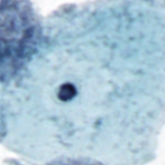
Cervical cytology, Papanicolaou stain.
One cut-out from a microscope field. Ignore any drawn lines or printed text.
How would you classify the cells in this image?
Superficial squamous cell(s).